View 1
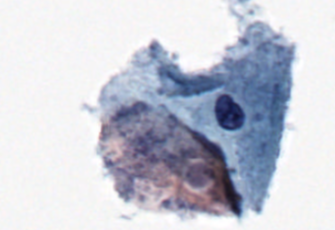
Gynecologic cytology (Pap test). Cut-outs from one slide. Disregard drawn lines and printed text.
Shift in flora suggestive of bacterial vaginosis.
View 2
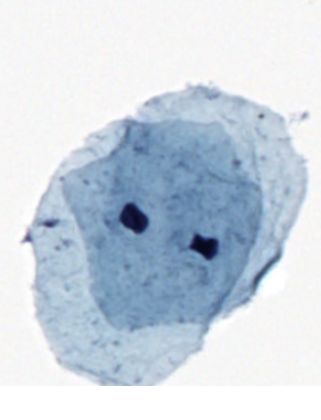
Superficial squamous cell(s). Category: normal cellular component.
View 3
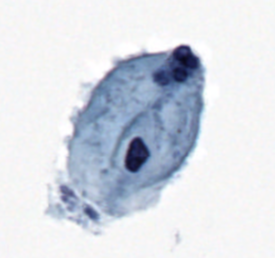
The finding here is intermediate squamous cell(s).
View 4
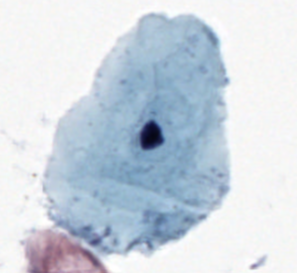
Read as superficial squamous cell(s).
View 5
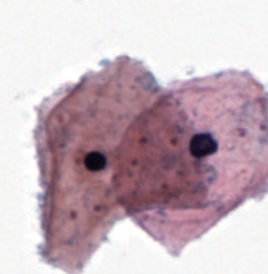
Seen here: superficial squamous cell(s) (category: normal cellular component).
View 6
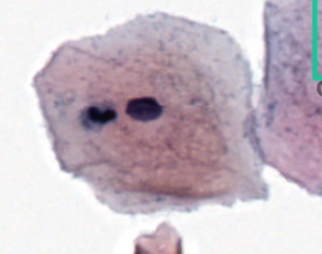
This shows superficial squamous cell(s).
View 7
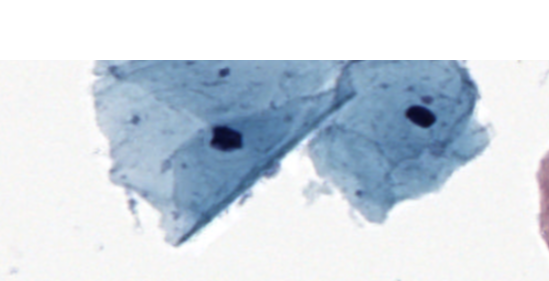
This shows superficial squamous cell(s).
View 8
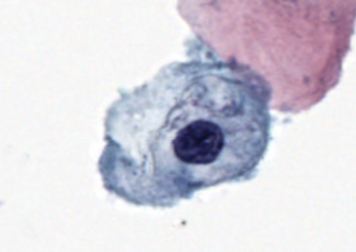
The finding here is atypical squamous cells of undetermined significance (ASC-US).